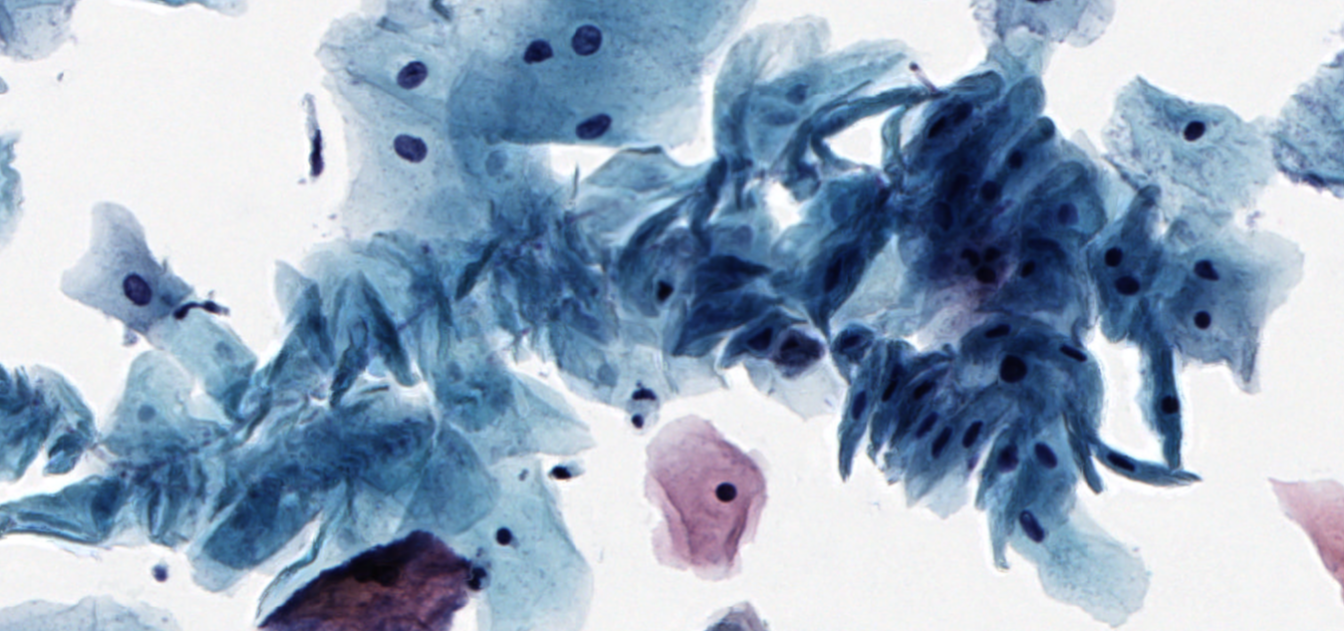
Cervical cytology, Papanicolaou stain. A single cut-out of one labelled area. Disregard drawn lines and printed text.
This shows fungal organisms morphologically consistent with Candida spp.